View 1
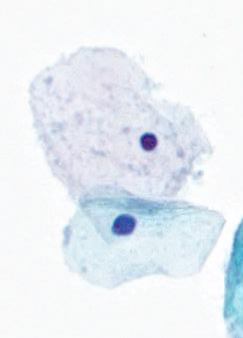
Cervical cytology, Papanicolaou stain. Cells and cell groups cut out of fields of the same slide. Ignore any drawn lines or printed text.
{"finding": "superficial squamous cell(s)", "category": "normal cellular component"}
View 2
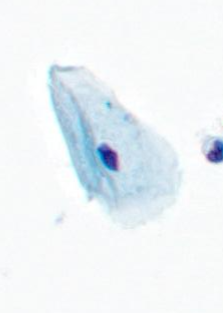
{"finding": "superficial squamous cell(s)", "category": "normal cellular component"}